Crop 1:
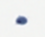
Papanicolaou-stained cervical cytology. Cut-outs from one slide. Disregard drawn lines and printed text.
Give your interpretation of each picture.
Trichomonas vaginalis. Category: organism.
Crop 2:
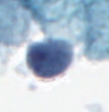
The finding here is Trichomonas vaginalis.
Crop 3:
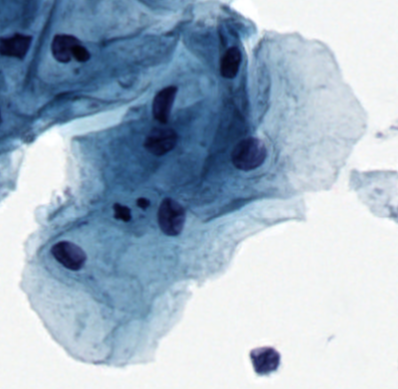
Interpretation: intermediate squamous cell(s).
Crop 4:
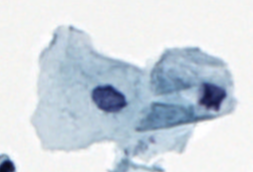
Interpretation: intermediate squamous cell(s).
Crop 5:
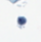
Seen here: Trichomonas vaginalis (category: organism).